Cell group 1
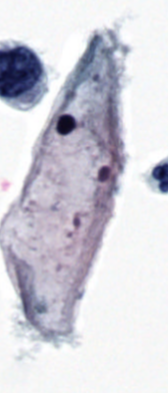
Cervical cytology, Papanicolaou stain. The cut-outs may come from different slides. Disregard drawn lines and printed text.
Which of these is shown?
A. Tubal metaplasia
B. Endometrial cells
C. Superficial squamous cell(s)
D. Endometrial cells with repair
C. Superficial squamous cell(s)
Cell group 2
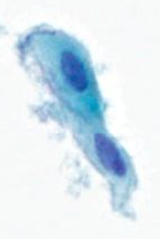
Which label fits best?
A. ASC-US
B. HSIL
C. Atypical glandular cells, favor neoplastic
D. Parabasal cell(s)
D. Parabasal cell(s)
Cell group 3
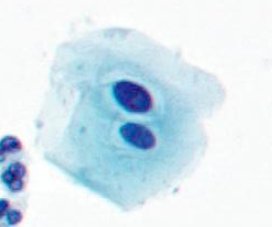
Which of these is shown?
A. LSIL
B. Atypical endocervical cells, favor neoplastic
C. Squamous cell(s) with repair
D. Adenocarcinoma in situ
A. LSIL